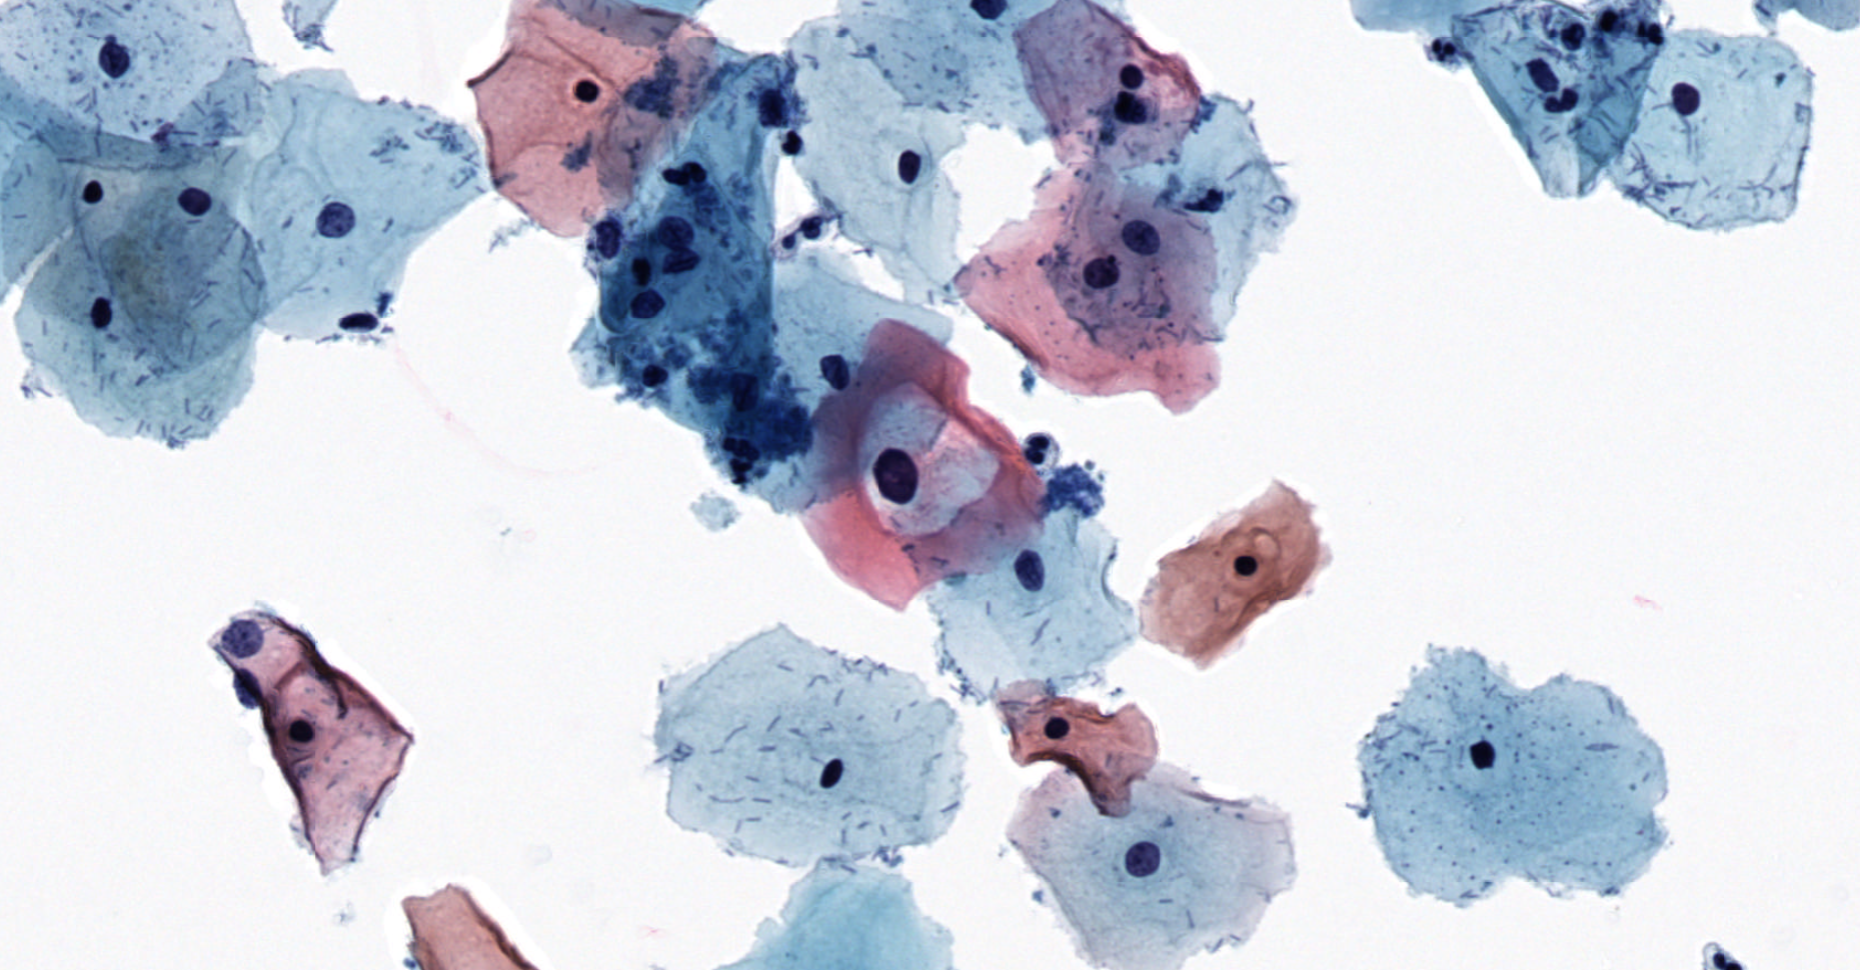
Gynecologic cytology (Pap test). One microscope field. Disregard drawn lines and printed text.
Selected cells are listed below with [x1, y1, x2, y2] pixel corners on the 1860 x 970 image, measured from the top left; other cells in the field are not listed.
LSIL at [745, 263, 1121, 630]